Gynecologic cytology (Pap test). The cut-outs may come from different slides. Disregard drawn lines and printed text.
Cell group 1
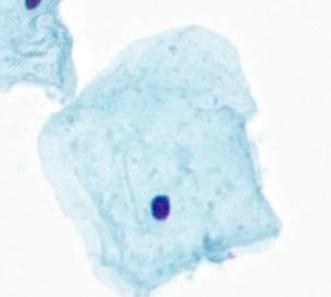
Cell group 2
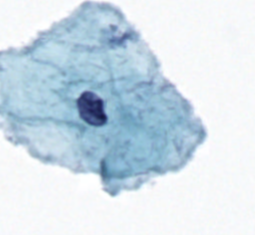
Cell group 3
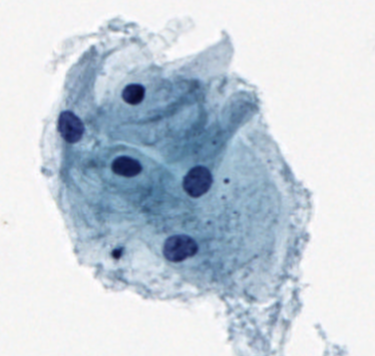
Cell group 1: superficial squamous cell(s)
Cell group 2: intermediate squamous cell(s)
Cell group 3: superficial squamous cell(s)